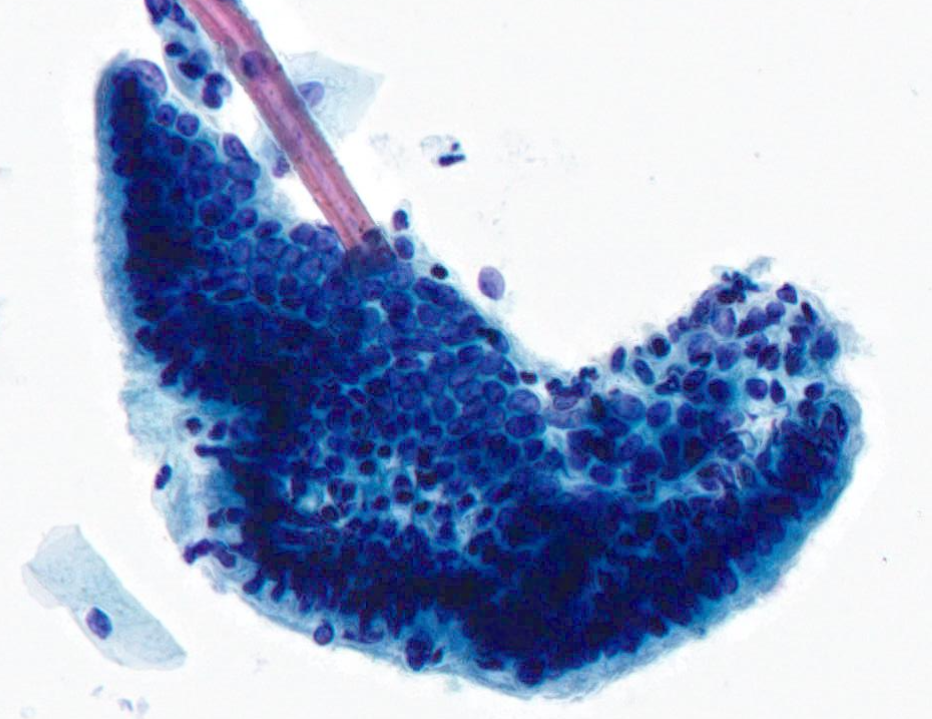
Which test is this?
Cervical Pap test under the microscope.
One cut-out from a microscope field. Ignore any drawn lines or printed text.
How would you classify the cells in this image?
The finding here is endocervical cell(s).